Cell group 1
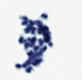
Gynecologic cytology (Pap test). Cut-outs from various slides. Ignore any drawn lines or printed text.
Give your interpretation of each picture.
This shows neutrophil(s).
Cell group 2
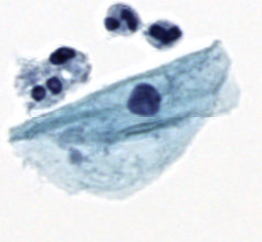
Read as intermediate squamous cell(s).
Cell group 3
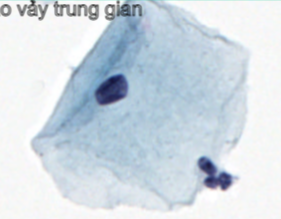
Intermediate squamous cell(s). Category: normal cellular component.